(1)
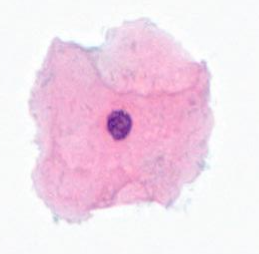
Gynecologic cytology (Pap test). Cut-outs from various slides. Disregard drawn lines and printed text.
Interpretation: superficial squamous cell(s).
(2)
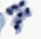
This shows polymorphonuclear neutrophil(s).
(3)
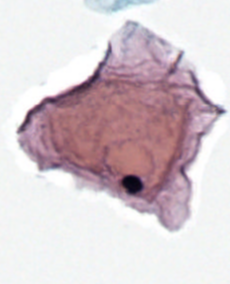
The finding here is superficial squamous cell(s).
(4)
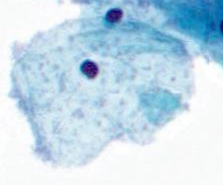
The finding here is shift in flora suggestive of bacterial vaginosis.
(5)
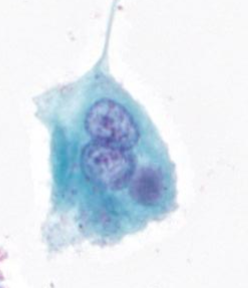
Seen here: atypical squamous cells of undetermined significance (ASC-US) (category: epithelial cell abnormality, squamous).